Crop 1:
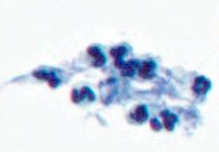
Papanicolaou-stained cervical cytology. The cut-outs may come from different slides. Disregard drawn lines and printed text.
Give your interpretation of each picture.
Neutrophil(s).
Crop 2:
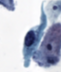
ASC-H.
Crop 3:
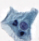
Intermediate squamous cell(s). Category: normal cellular component.
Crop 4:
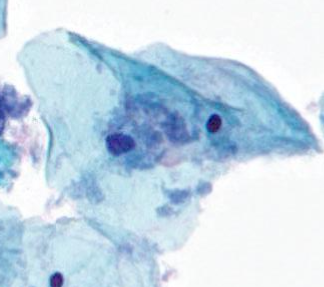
Read as intermediate squamous cell(s).
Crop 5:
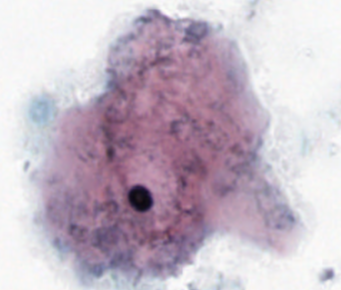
Interpretation: superficial squamous cell(s).